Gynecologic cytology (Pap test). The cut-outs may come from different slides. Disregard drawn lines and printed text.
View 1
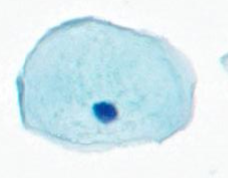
{"finding": "superficial squamous cell(s)", "category": "normal cellular component"}
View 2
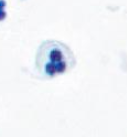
{"finding": "neutrophil(s)"}
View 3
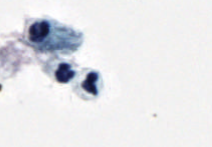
{"finding": "neutrophil(s)"}
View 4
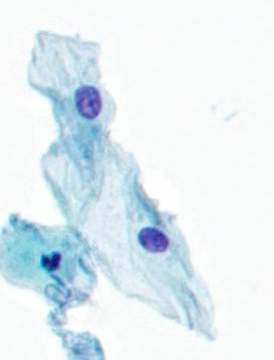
{"finding": "intermediate squamous cell(s)", "category": "normal cellular component"}
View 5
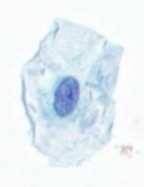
{"finding": "intermediate squamous cell(s)", "category": "normal cellular component"}